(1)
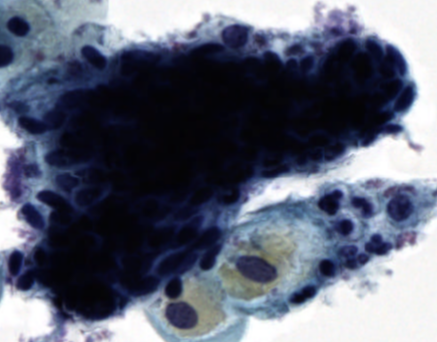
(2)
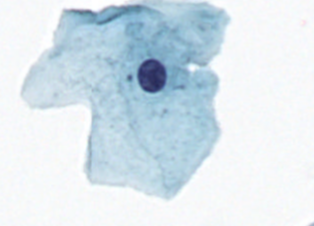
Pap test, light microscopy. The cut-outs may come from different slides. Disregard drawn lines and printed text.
Image 1: HSIL
Image 2: intermediate squamous cell(s)